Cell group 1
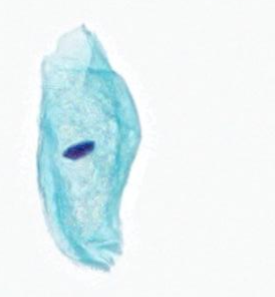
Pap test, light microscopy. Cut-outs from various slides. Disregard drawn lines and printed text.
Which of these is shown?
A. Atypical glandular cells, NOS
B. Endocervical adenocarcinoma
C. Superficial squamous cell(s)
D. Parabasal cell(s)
C. Superficial squamous cell(s)
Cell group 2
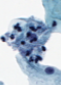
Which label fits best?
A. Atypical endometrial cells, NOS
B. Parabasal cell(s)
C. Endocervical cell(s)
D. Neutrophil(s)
D. Neutrophil(s)
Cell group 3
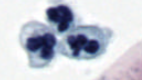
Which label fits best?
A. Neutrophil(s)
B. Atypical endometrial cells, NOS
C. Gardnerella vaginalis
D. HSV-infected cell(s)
A. Neutrophil(s)